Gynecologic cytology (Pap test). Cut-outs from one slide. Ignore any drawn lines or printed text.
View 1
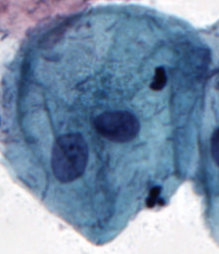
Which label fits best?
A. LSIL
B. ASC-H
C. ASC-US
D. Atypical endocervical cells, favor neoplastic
C. ASC-US
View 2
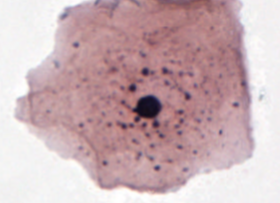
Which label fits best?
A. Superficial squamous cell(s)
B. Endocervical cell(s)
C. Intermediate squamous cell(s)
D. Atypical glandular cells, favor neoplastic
A. Superficial squamous cell(s)
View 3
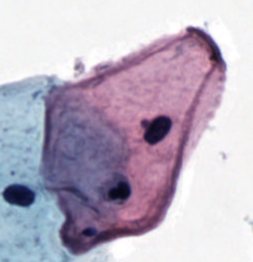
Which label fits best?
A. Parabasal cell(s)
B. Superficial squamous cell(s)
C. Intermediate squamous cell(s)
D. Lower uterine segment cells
B. Superficial squamous cell(s)